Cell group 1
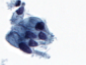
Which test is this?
Papanicolaou-stained cervical cytology.
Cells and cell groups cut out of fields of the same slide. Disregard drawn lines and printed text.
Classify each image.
This shows endocervical glandular cell(s).
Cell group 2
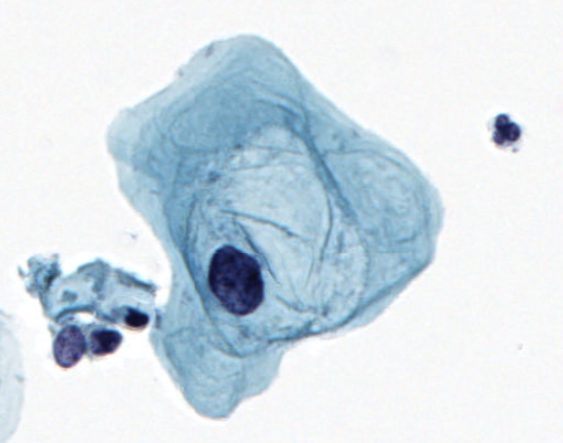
Low-grade squamous intraepithelial lesion (LSIL). Category: epithelial cell abnormality, squamous.
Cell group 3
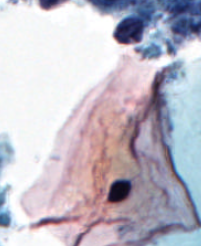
Seen here: superficial squamous cell(s) (category: normal cellular component).
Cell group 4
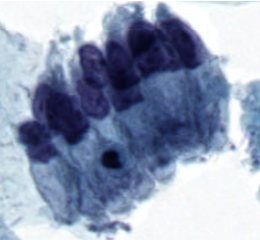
This shows endocervical glandular cell(s).
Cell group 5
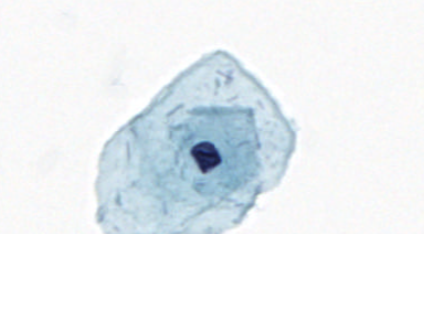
Seen here: intermediate squamous cell(s) (category: normal cellular component).